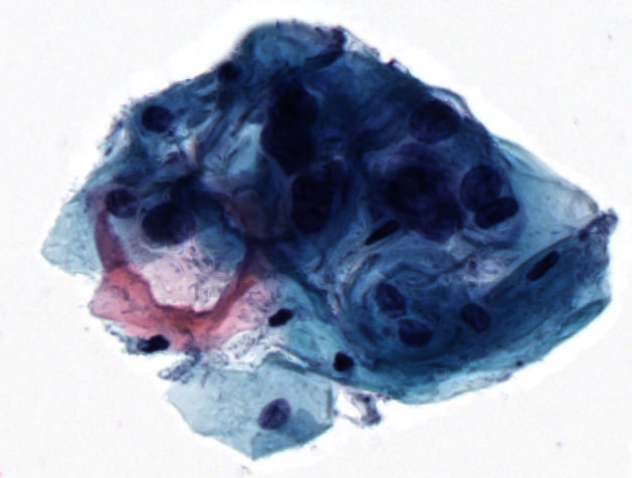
Cervical cytology, Papanicolaou stain.
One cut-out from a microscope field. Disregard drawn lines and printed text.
LSIL. Category: epithelial cell abnormality, squamous.